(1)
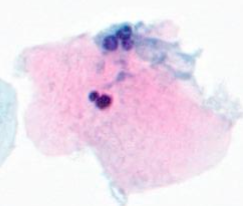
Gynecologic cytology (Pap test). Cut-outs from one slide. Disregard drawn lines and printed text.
The finding here is superficial squamous cell(s).
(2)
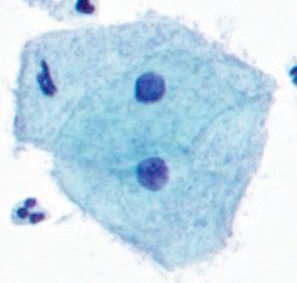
Interpretation: intermediate squamous cell(s).
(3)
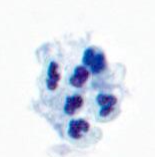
The finding here is polymorphonuclear neutrophil(s).
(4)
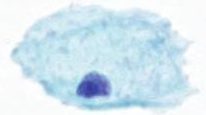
Seen here: intermediate squamous cell(s) (category: normal cellular component).
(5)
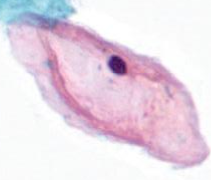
The finding here is superficial squamous cell(s).
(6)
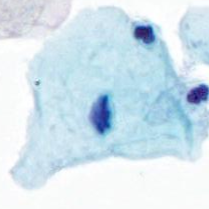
This shows intermediate squamous cell(s).
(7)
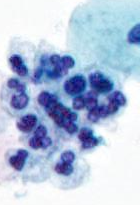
Interpretation: polymorphonuclear neutrophil(s).
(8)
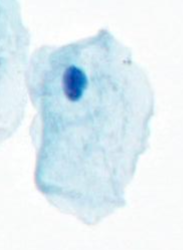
Read as intermediate squamous cell(s).